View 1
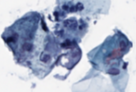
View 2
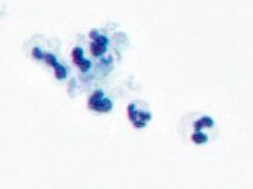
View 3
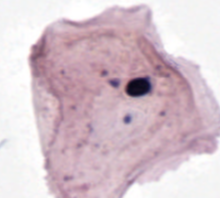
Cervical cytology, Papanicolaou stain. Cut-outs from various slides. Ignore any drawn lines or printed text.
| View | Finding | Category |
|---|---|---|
| 1 | Gardnerella vaginalis | organism |
| 2 | neutrophil(s) | - |
| 3 | superficial squamous cell(s) | normal cellular component |